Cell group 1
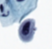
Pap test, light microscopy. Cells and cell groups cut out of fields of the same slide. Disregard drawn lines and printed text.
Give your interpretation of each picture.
ASC-H.
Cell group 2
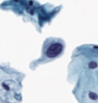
This shows low-grade squamous intraepithelial lesion (LSIL).
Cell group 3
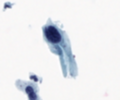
The finding here is ASC-H.
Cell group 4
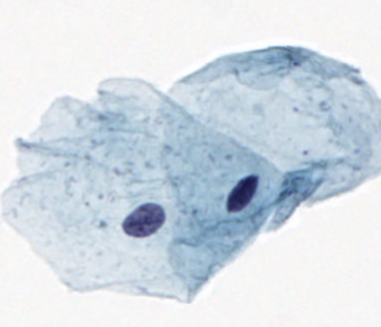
Read as intermediate squamous cell(s).
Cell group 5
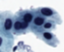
The finding here is ASC-H.
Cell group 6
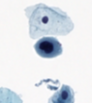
Interpretation: ASC-H.
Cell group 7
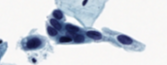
This shows ASC-H.
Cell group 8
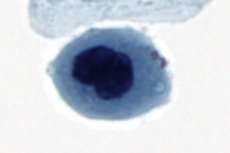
ASC-H.